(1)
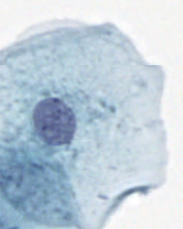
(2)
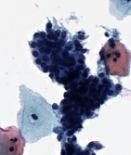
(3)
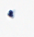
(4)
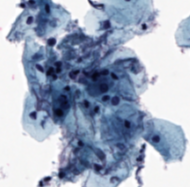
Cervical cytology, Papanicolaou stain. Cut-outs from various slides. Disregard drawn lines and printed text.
Image 1: intermediate squamous cell(s)
Image 2: endocervical glandular cell(s)
Image 3: neutrophil(s)
Image 4: Gardnerella vaginalis (shift in flora suggestive of bacterial vaginosis)